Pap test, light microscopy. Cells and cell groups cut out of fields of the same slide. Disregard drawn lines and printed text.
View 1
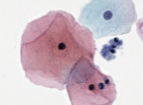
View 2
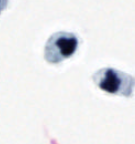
View 1: superficial squamous cell(s)
View 2: neutrophil(s)